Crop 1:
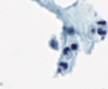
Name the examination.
Cervical Pap test under the microscope.
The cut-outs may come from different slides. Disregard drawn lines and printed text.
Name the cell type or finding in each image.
Trichomonas vaginalis.
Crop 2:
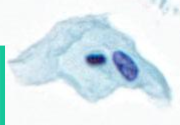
Seen here: ASC-US (category: epithelial cell abnormality, squamous).
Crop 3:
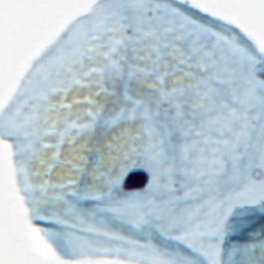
Interpretation: superficial squamous cell(s).
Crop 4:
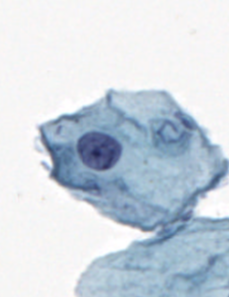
Intermediate squamous cell(s). Category: normal cellular component.
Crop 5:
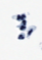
This shows polymorphonuclear neutrophil(s).
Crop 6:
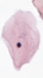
Interpretation: superficial squamous cell(s).